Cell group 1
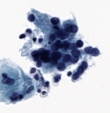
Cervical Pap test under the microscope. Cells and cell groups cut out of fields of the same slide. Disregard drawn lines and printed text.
LSIL. Category: epithelial cell abnormality, squamous.
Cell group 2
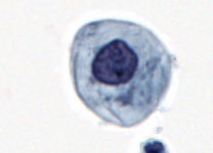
Seen here: LSIL (category: epithelial cell abnormality, squamous).
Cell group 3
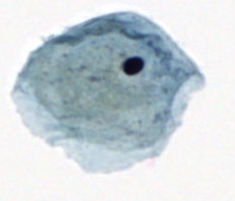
Seen here: superficial squamous cell(s) (category: normal cellular component).
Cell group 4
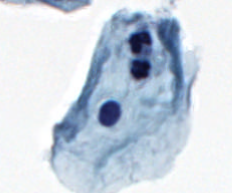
Interpretation: superficial squamous cell(s).
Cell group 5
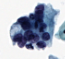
ASC-H. Category: epithelial cell abnormality, squamous.